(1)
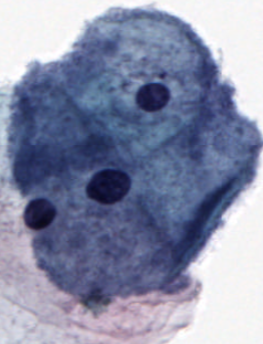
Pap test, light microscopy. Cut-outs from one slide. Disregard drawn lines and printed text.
Shift in flora suggestive of bacterial vaginosis.
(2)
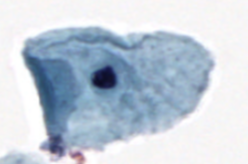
Seen here: superficial squamous cell(s) (category: normal cellular component).